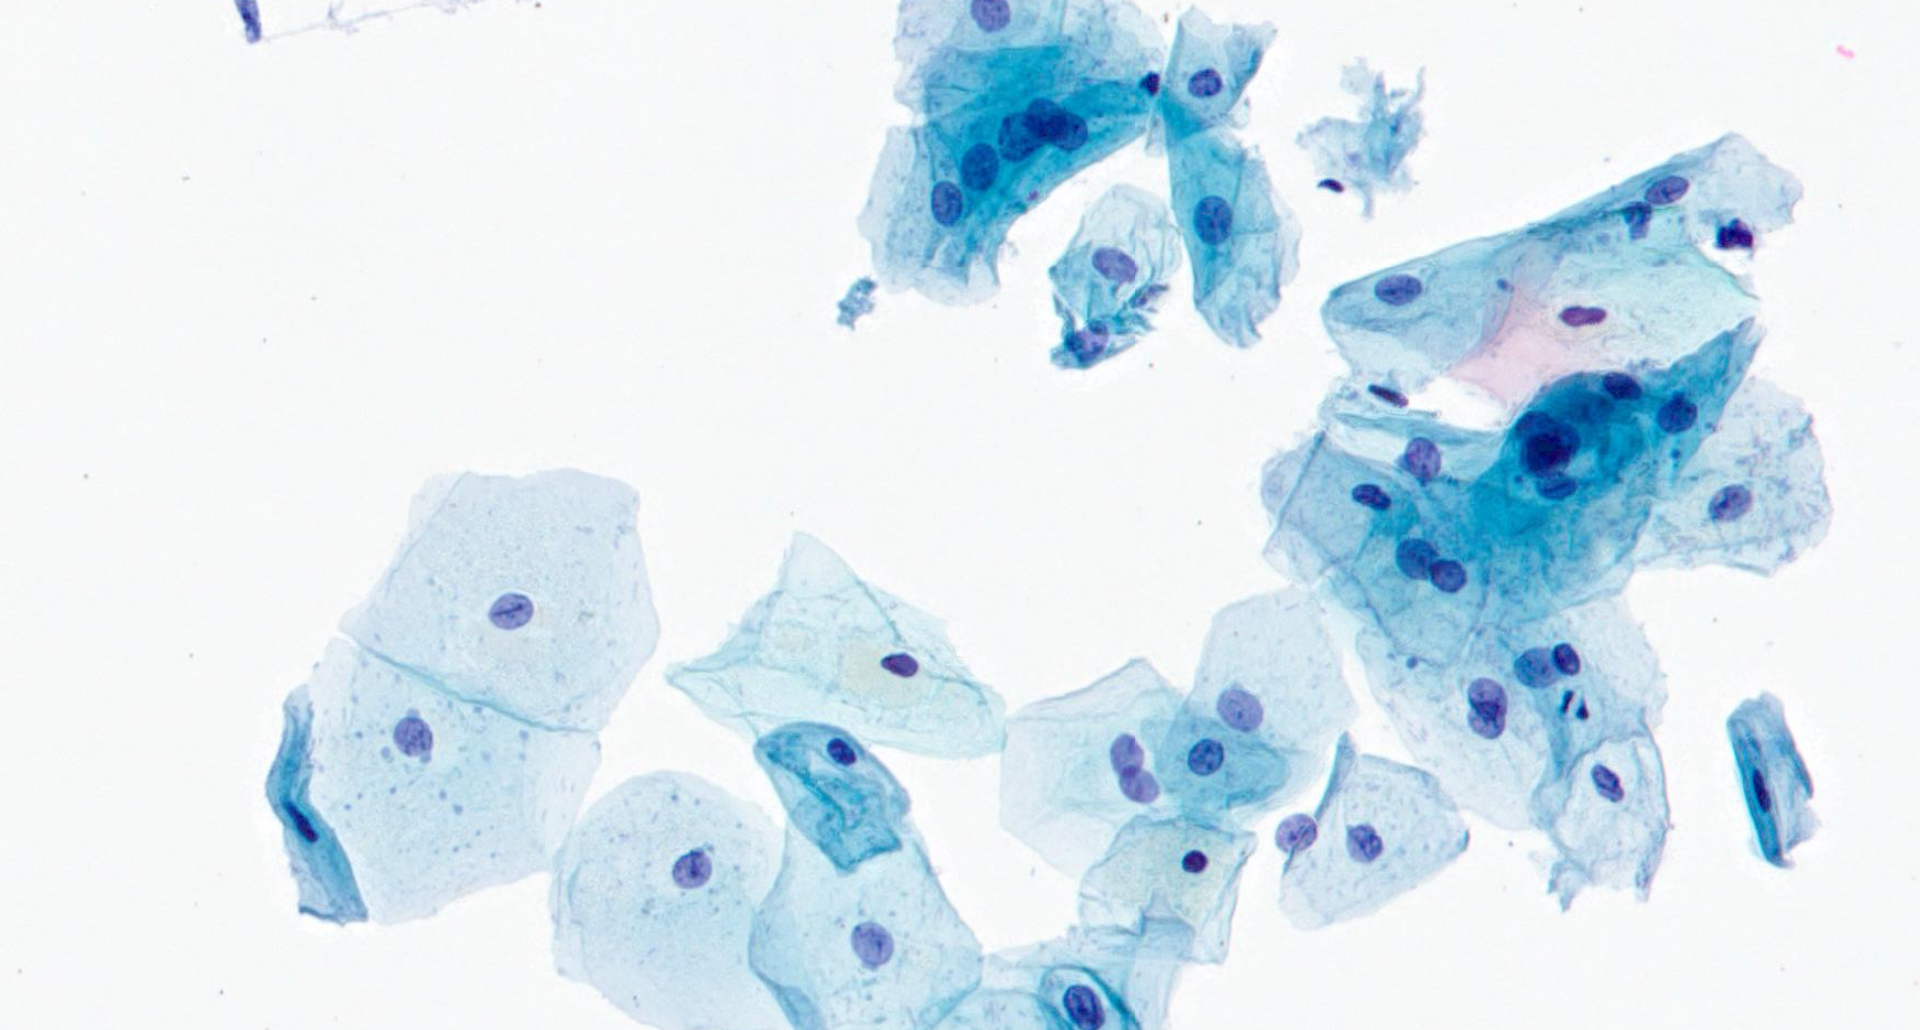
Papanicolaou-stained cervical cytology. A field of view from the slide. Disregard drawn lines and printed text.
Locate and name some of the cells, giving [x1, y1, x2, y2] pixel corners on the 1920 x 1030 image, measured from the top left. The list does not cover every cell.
Intermediate squamous cell(s) at [234, 451, 663, 945]
Intermediate squamous cell(s) at [521, 539, 1478, 1030]
Intermediate squamous cell(s) at [740, 715, 925, 879]
Intermediate squamous cell(s) at [853, 0, 1311, 381]
Intermediate squamous cell(s) at [1254, 135, 1836, 909]
Intermediate squamous cell(s) at [1257, 719, 1493, 943]
Superficial squamous cell(s) at [1719, 676, 1850, 879]